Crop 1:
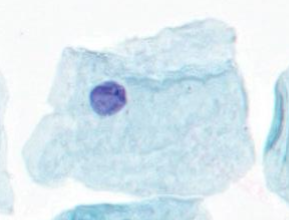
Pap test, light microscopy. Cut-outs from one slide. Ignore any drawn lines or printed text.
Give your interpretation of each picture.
The finding here is intermediate squamous cell(s).
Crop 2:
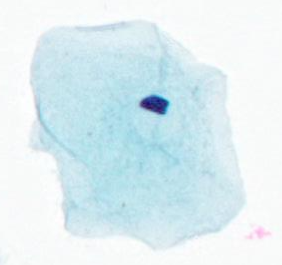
Seen here: superficial squamous cell(s) (category: normal cellular component).
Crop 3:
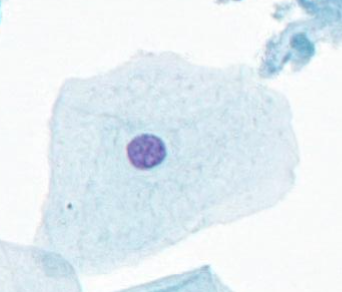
This shows intermediate squamous cell(s).
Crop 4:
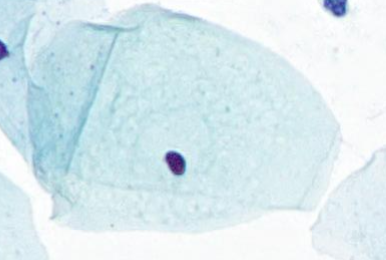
Read as superficial squamous cell(s).
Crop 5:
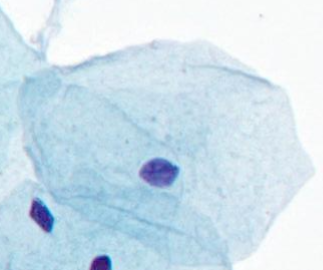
Seen here: intermediate squamous cell(s) (category: normal cellular component).
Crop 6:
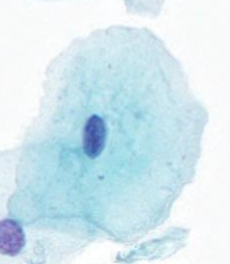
Seen here: intermediate squamous cell(s) (category: normal cellular component).